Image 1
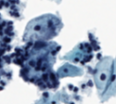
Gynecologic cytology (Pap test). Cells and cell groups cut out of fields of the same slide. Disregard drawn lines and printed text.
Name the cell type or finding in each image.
Read as Gardnerella vaginalis.
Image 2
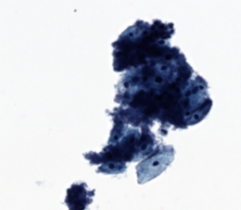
Gardnerella vaginalis. Category: organism.
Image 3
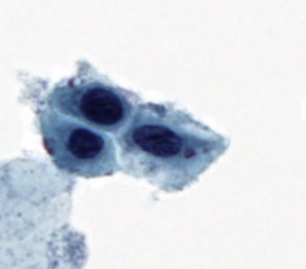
The finding here is atypical squamous cells, cannot exclude HSIL (ASC-H).
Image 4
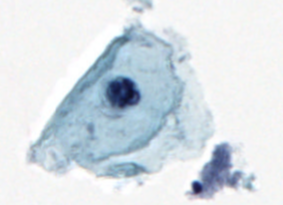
Read as intermediate squamous cell(s).